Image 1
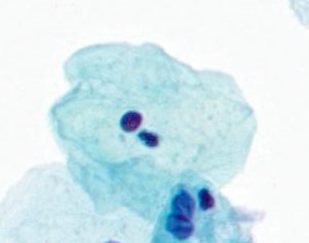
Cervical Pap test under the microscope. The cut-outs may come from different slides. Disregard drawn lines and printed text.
Finding: superficial squamous cell(s)
Category: normal cellular component
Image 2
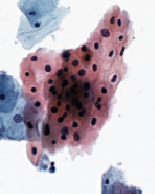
Finding: ASC-US
Category: epithelial cell abnormality, squamous